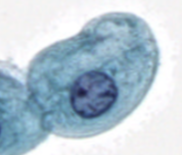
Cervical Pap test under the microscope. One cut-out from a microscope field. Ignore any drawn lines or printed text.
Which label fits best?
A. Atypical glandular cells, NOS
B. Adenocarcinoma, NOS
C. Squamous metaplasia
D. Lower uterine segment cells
C. Squamous metaplasia